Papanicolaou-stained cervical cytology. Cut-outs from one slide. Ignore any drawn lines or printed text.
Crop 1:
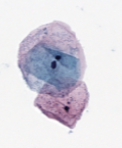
The finding here is superficial squamous cell(s).
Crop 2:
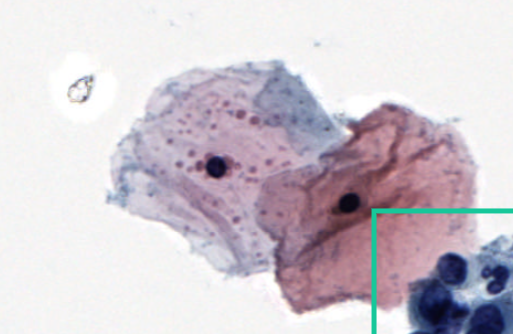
Interpretation: superficial squamous cell(s).
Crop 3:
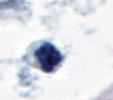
The finding here is neutrophil(s).
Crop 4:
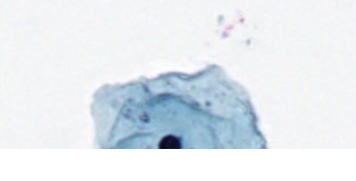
Read as superficial squamous cell(s).
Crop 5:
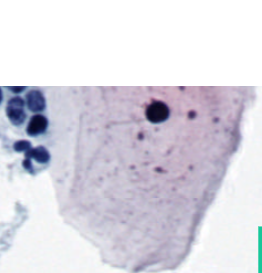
Interpretation: superficial squamous cell(s).
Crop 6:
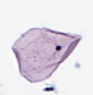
Interpretation: superficial squamous cell(s).
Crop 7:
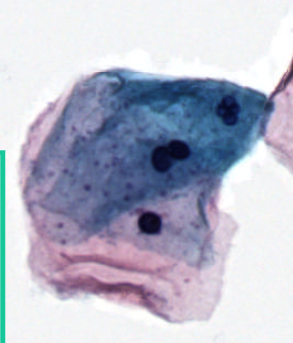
Seen here: superficial squamous cell(s) (category: normal cellular component).
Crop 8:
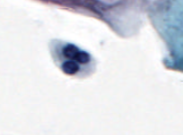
The finding here is neutrophil(s).